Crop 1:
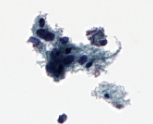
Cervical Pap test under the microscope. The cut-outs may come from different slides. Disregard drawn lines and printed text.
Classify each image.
Seen here: HSIL (category: epithelial cell abnormality, squamous).
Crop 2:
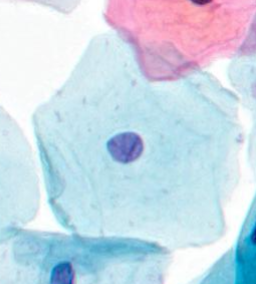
Intermediate squamous cell(s).
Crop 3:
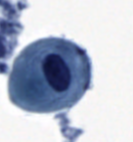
Read as parabasal cell(s).
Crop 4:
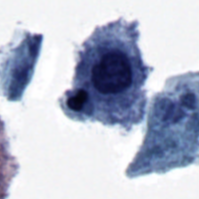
This shows atypical squamous cells, cannot exclude HSIL (ASC-H).
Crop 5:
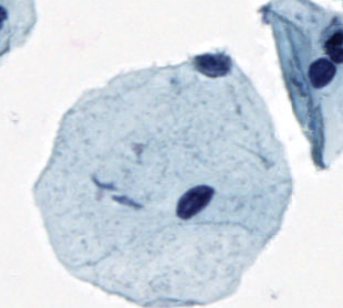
This shows intermediate squamous cell(s).